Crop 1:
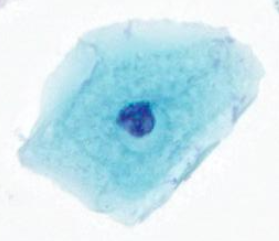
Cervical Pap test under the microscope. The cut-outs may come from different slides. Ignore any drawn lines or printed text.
{"finding": "intermediate squamous cell(s)", "category": "normal cellular component"}
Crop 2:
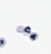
{"finding": "neutrophil(s)"}
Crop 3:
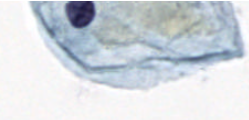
{"finding": "intermediate squamous cell(s)", "category": "normal cellular component"}
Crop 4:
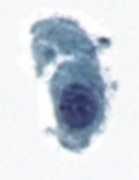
{"finding": "parabasal cell(s)", "category": "normal cellular component"}
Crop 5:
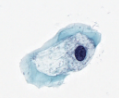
{"finding": "LSIL", "category": "epithelial cell abnormality, squamous"}
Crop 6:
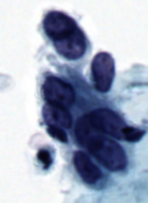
{"finding": "HSIL", "category": "epithelial cell abnormality, squamous"}
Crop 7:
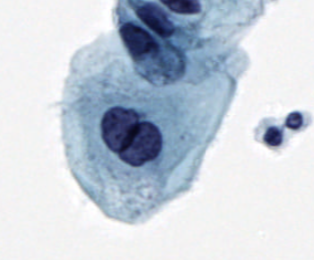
{"finding": "ASC-US", "category": "epithelial cell abnormality, squamous"}
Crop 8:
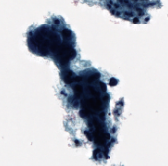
{"finding": "atypical glandular cells, favor neoplastic", "category": "epithelial cell abnormality, glandular"}